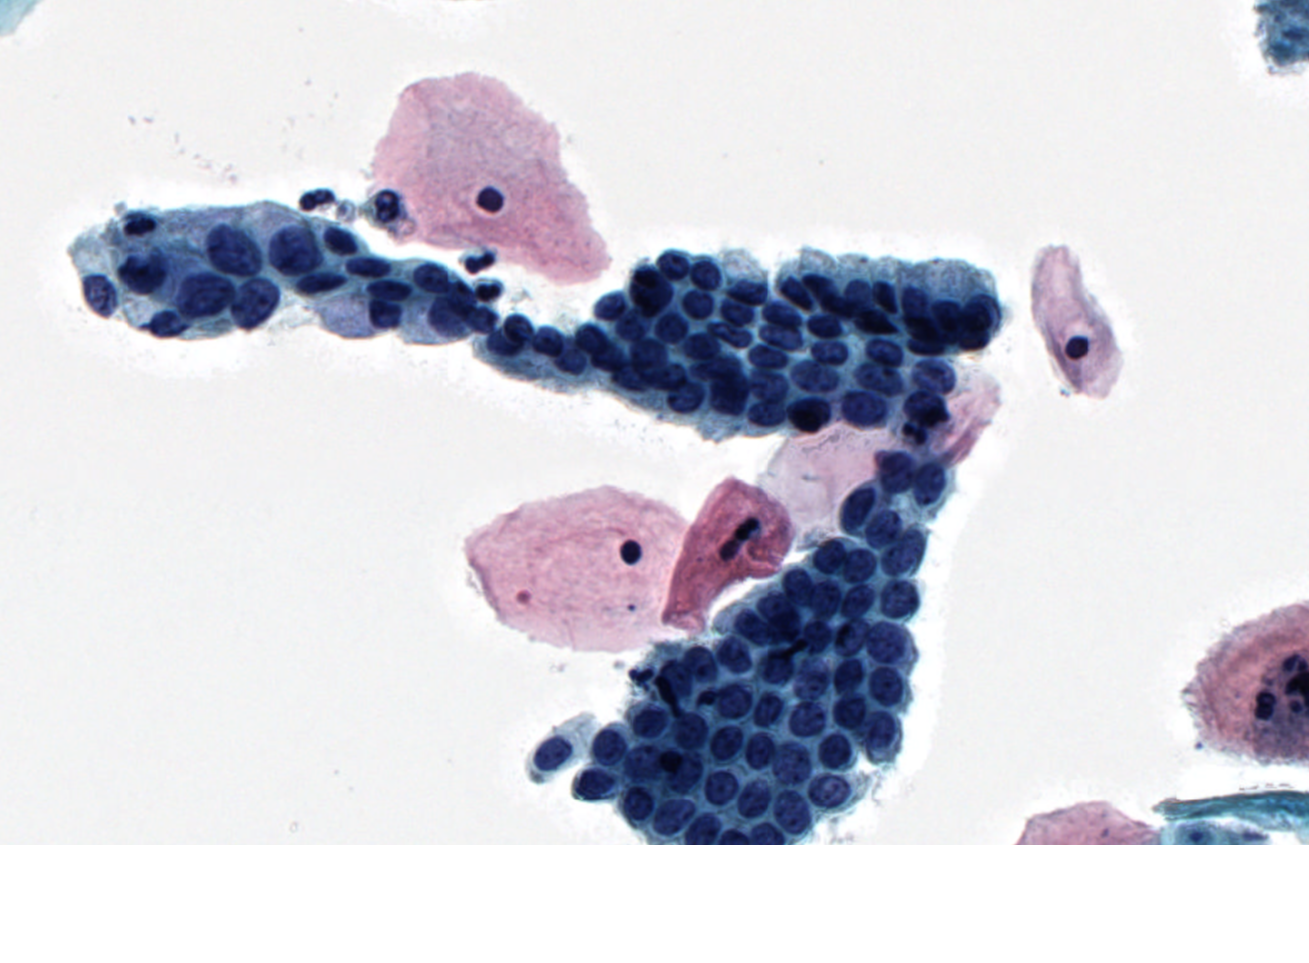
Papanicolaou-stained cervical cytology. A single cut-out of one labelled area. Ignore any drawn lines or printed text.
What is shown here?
This shows endocervical cell(s).